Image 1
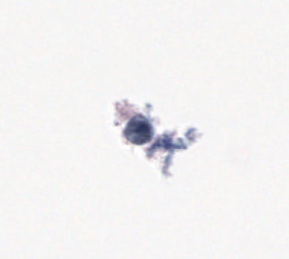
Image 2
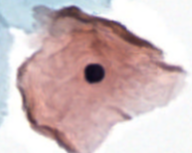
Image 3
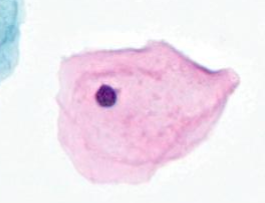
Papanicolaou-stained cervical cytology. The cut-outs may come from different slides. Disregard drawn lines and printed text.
Image 1: Trichomonas vaginalis
Image 2: superficial squamous cell(s)
Image 3: superficial squamous cell(s)